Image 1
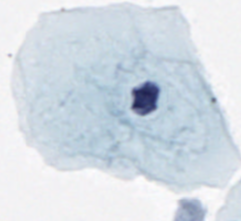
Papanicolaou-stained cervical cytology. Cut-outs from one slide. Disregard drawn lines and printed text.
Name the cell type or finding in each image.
Seen here: intermediate squamous cell(s) (category: normal cellular component).
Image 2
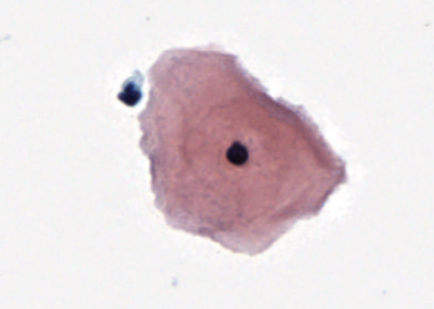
Superficial squamous cell(s). Category: normal cellular component.
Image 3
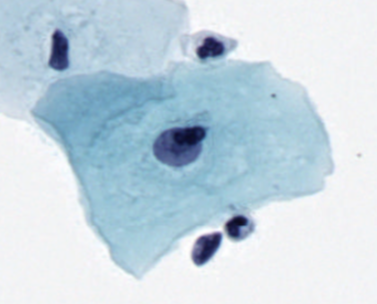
Read as intermediate squamous cell(s).
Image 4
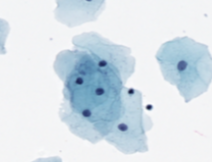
Seen here: intermediate squamous cell(s) (category: normal cellular component).
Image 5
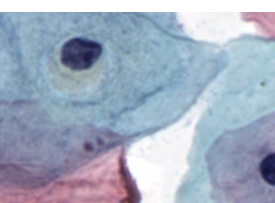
Interpretation: intermediate squamous cell(s).
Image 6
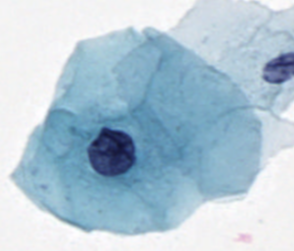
Intermediate squamous cell(s). Category: normal cellular component.